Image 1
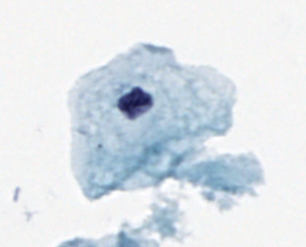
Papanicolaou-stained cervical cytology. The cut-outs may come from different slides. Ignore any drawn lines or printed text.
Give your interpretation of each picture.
Intermediate squamous cell(s).
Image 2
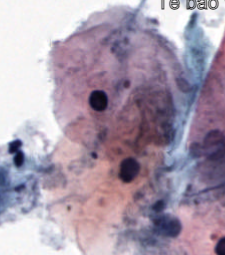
Interpretation: superficial squamous cell(s).
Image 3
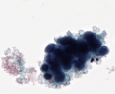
Interpretation: atypical glandular cells, NOS.
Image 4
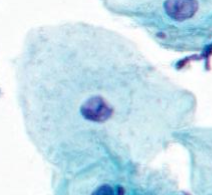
Intermediate squamous cell(s).
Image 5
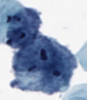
Seen here: shift in flora suggestive of bacterial vaginosis (category: organism).
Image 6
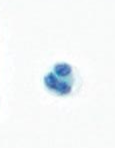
This shows neutrophil(s).